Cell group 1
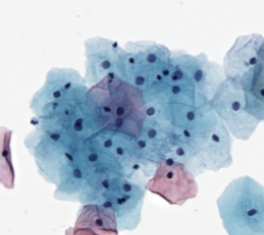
Cervical Pap test under the microscope.
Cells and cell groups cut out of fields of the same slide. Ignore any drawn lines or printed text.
Interpretation: intermediate squamous cell(s).
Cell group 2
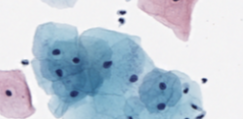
Interpretation: intermediate squamous cell(s).
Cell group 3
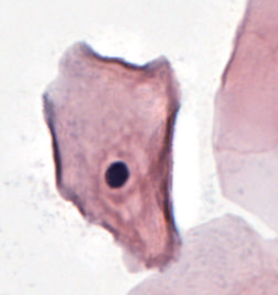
Read as superficial squamous cell(s).